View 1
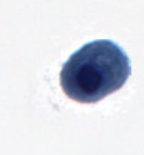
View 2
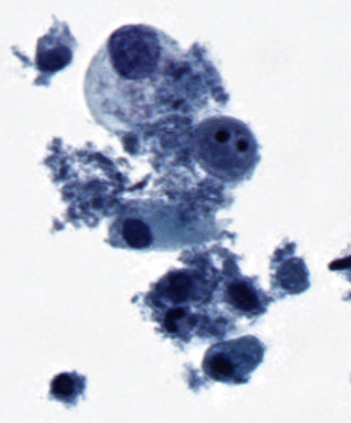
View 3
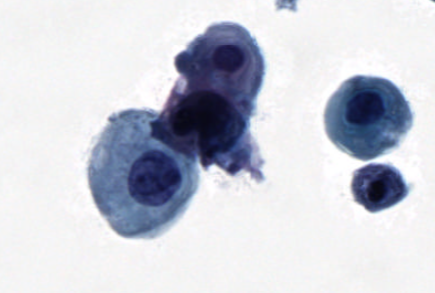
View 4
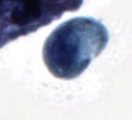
Papanicolaou-stained cervical cytology.
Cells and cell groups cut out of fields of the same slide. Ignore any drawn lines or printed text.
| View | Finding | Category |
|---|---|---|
| 1 | parabasal cell(s) | normal cellular component |
| 2 | parabasal cell(s) | normal cellular component |
| 3 | ASC-H | epithelial cell abnormality, squamous |
| 4 | basal cell(s) | normal cellular component |